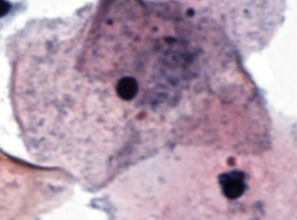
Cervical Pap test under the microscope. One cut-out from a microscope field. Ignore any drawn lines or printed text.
Superficial squamous cell(s).